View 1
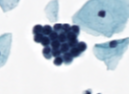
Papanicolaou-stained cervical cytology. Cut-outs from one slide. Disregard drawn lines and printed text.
Endocervical cell(s). Category: normal cellular component.
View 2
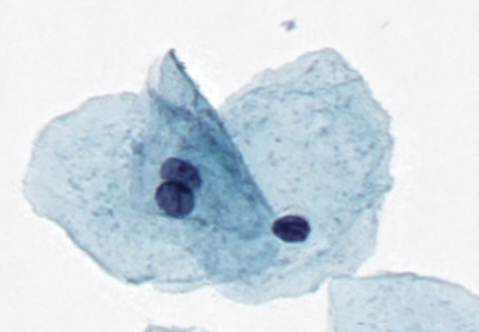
The finding here is intermediate squamous cell(s).
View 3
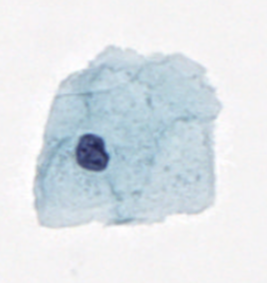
Read as intermediate squamous cell(s).
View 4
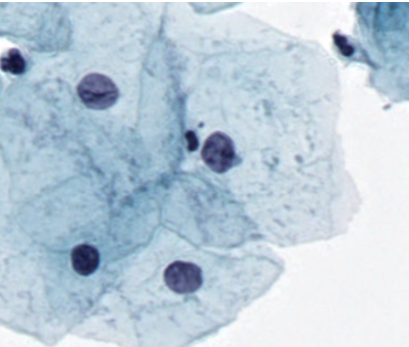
The finding here is intermediate squamous cell(s).